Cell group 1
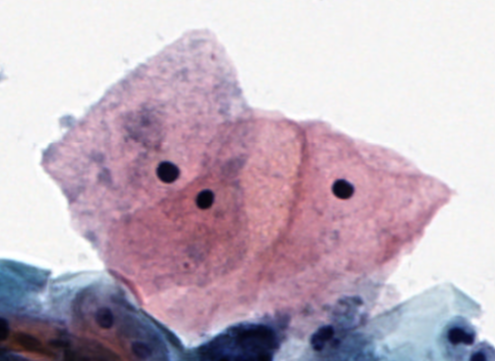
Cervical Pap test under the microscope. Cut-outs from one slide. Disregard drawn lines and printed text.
{"finding": "Gardnerella vaginalis", "category": "organism"}
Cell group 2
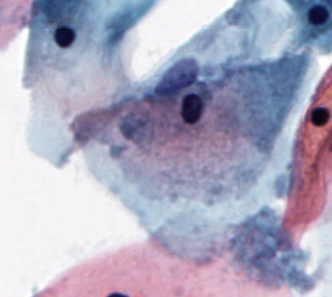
{"finding": "Gardnerella vaginalis", "category": "organism"}
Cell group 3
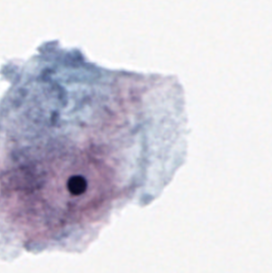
{"finding": "Gardnerella vaginalis", "category": "organism"}